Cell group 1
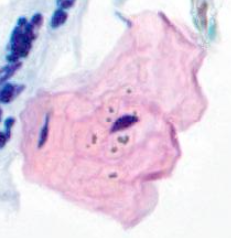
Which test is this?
Gynecologic cytology (Pap test).
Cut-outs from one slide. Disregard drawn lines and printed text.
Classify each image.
Seen here: superficial squamous cell(s) (category: normal cellular component).
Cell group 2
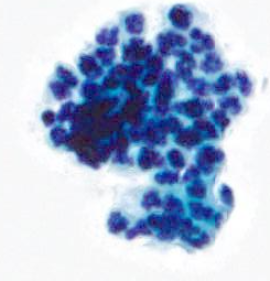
Interpretation: polymorphonuclear neutrophil(s).